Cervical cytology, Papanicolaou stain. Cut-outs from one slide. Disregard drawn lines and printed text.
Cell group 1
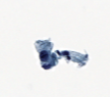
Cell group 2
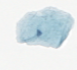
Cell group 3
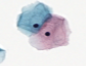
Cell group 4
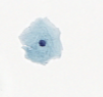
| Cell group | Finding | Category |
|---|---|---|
| 1 | endocervical glandular cell(s) | normal cellular component |
| 2 | superficial squamous cell(s) | normal cellular component |
| 3 | superficial squamous cell(s) | normal cellular component |
| 4 | superficial squamous cell(s) | normal cellular component |